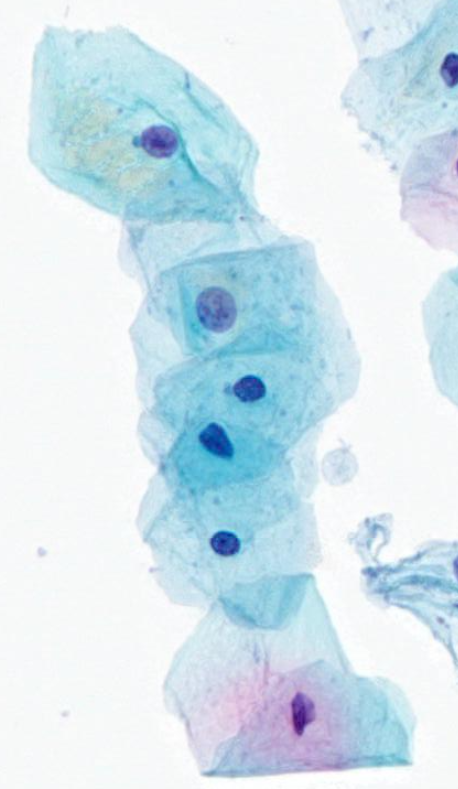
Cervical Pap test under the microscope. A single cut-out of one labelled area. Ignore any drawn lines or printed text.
{"finding": "intermediate squamous cell(s)", "category": "normal cellular component"}